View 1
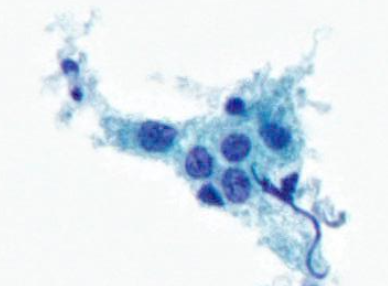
Cervical Pap test under the microscope.
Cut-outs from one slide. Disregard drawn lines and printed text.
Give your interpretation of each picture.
Read as parabasal cell(s).
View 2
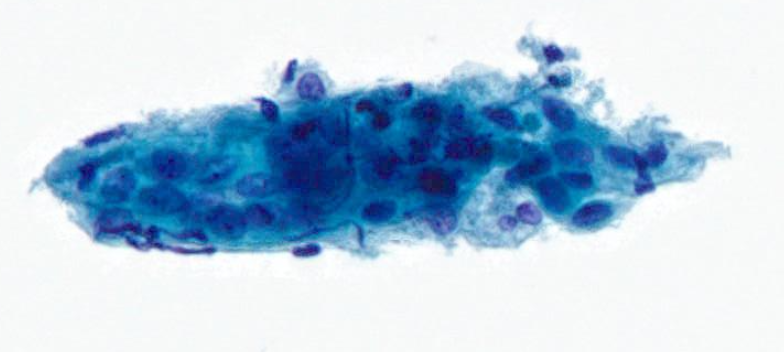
Read as parabasal cell(s).
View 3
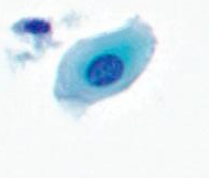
Read as parabasal cell(s).
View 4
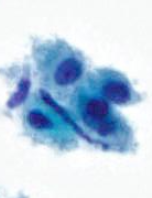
This shows parabasal cell(s).
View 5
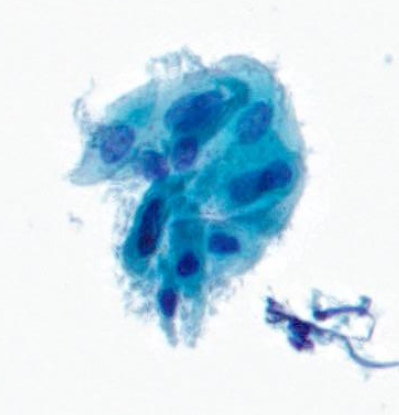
Seen here: squamous metaplasia (category: non-neoplastic finding).
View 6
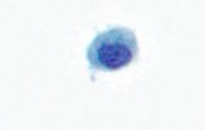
Basal cell(s). Category: normal cellular component.
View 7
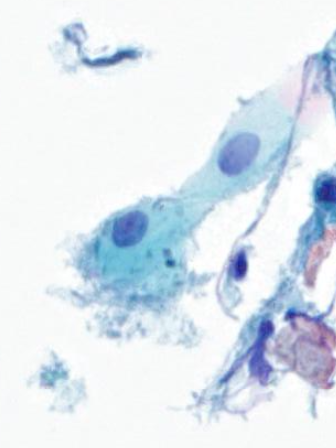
Parabasal cell(s).
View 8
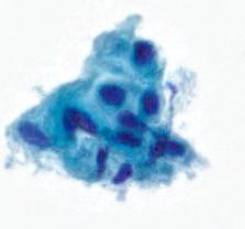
Read as parabasal cell(s).